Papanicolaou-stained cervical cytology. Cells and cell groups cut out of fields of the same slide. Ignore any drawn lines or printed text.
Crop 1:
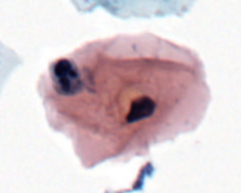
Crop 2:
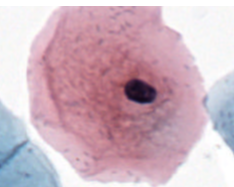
Crop 1: superficial squamous cell(s)
Crop 2: superficial squamous cell(s)